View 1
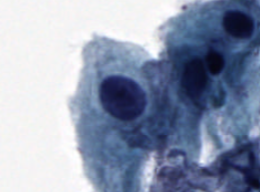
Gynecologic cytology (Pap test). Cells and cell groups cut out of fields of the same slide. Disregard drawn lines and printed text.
The finding here is atypical squamous cells of undetermined significance (ASC-US).
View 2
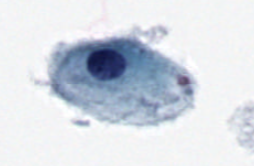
Seen here: parabasal cell(s) (category: normal cellular component).
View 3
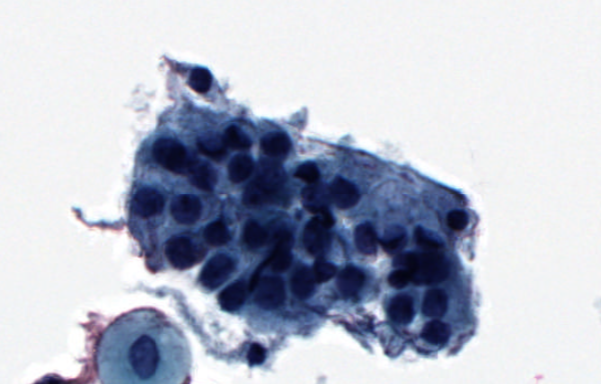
Read as endocervical cell(s).